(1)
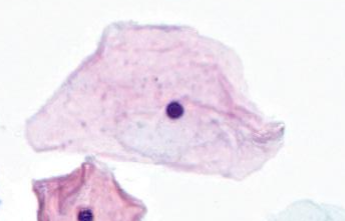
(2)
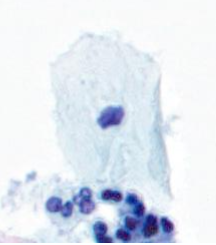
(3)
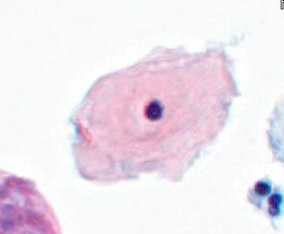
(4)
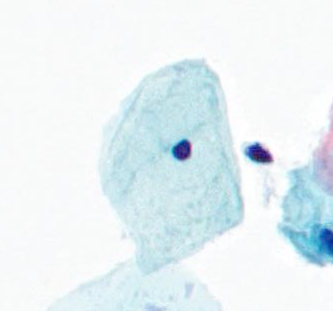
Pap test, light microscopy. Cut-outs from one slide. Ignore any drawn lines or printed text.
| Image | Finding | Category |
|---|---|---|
| 1 | superficial squamous cell(s) | normal cellular component |
| 2 | intermediate squamous cell(s) | normal cellular component |
| 3 | superficial squamous cell(s) | normal cellular component |
| 4 | superficial squamous cell(s) | normal cellular component |